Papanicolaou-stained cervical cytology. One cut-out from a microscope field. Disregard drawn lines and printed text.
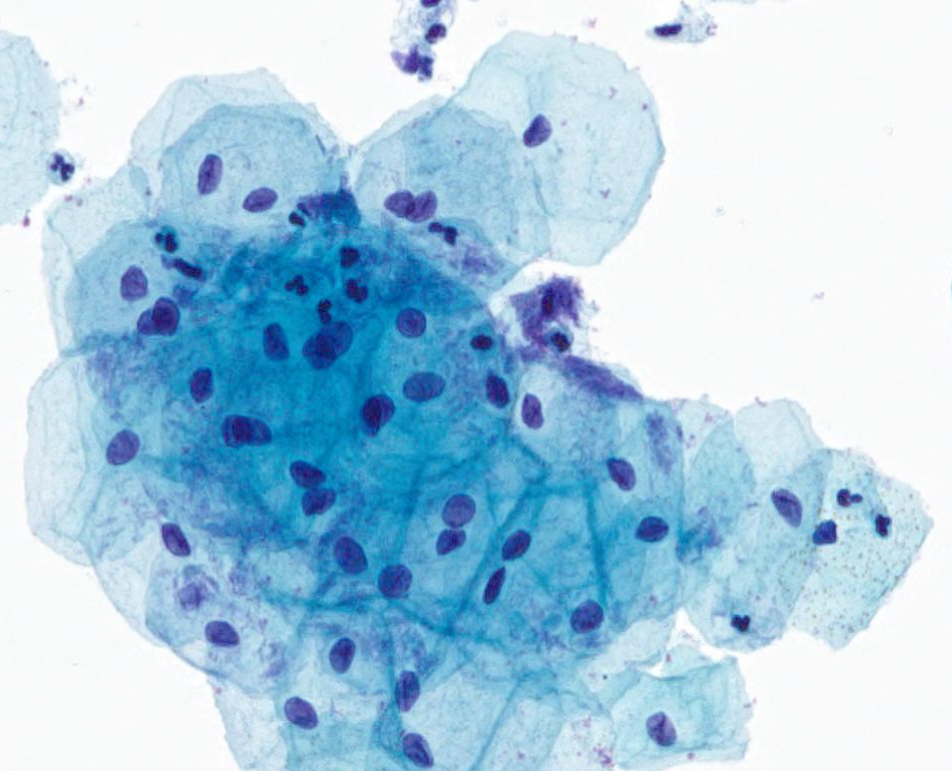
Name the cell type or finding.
Read as intermediate squamous cell(s).